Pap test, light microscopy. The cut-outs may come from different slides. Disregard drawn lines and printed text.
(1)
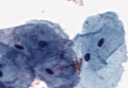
Intermediate squamous cell(s).
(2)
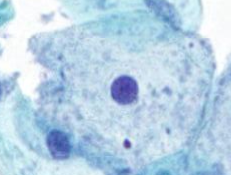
Intermediate squamous cell(s).
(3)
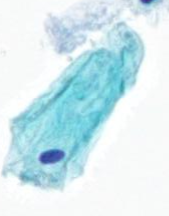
Intermediate squamous cell(s). Category: normal cellular component.
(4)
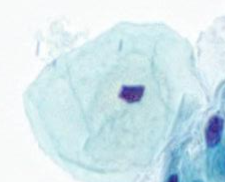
Seen here: superficial squamous cell(s) (category: normal cellular component).